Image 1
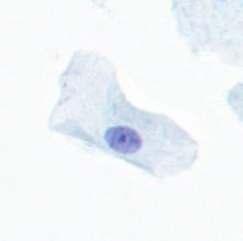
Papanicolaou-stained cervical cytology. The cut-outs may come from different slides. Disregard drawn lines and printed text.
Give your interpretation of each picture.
Intermediate squamous cell(s). Category: normal cellular component.
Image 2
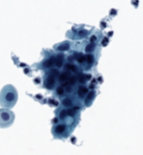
Seen here: squamous metaplasia (category: non-neoplastic finding).
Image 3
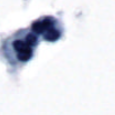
Read as neutrophil(s).
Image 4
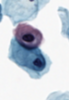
Read as ASC-US.